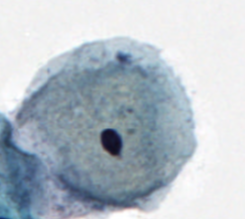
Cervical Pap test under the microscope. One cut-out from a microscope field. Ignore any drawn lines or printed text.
This shows superficial squamous cell(s).